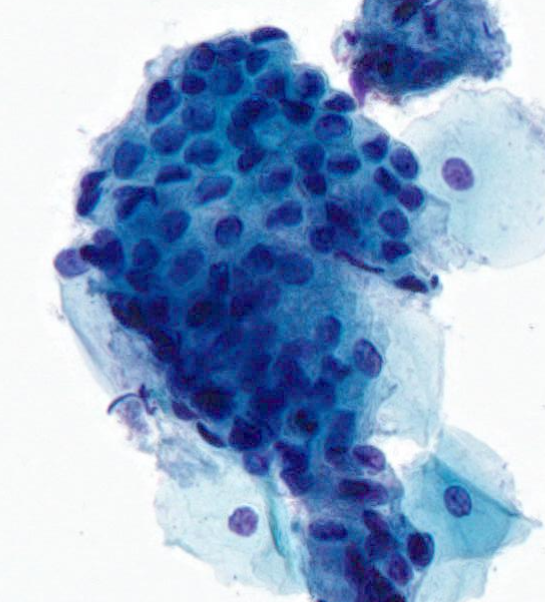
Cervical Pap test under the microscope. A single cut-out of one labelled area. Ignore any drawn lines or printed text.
Endocervical cell(s). Category: normal cellular component.